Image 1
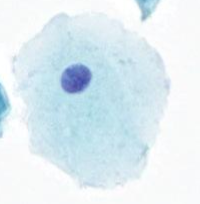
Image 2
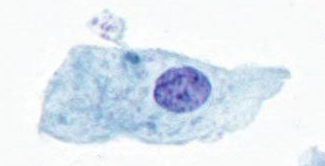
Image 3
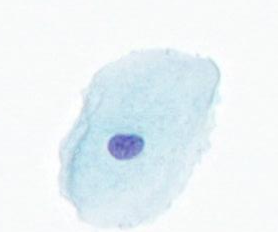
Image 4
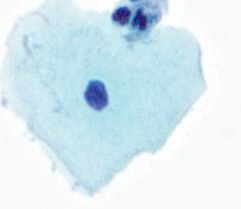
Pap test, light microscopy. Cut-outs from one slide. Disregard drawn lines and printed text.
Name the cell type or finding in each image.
Image 1: intermediate squamous cell(s)
Image 2: ASC-US
Image 3: intermediate squamous cell(s)
Image 4: intermediate squamous cell(s)